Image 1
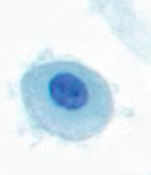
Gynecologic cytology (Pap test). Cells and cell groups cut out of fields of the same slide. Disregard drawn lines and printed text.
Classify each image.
Parabasal cell(s). Category: normal cellular component.
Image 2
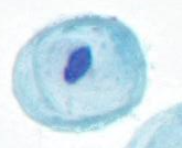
Intermediate squamous cell(s).
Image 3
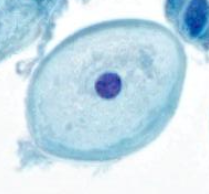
The finding here is intermediate squamous cell(s).
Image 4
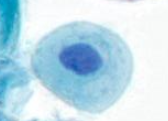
Read as parabasal cell(s).
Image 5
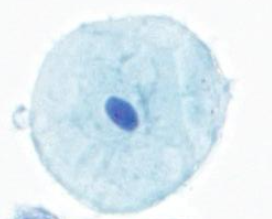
Intermediate squamous cell(s).